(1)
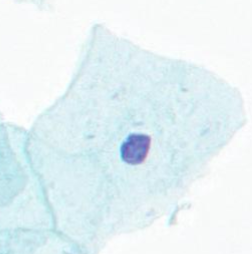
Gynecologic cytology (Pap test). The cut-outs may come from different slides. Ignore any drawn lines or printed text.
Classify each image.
Read as intermediate squamous cell(s).
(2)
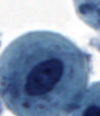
Parabasal cell(s).
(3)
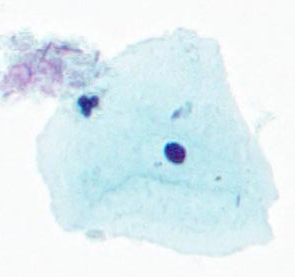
Interpretation: superficial squamous cell(s).
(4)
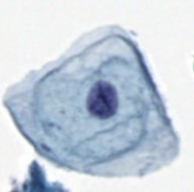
Intermediate squamous cell(s).